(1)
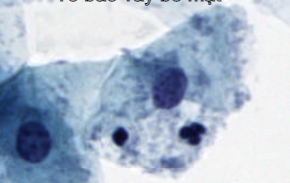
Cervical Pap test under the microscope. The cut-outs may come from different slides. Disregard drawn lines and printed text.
Seen here: intermediate squamous cell(s) (category: normal cellular component).
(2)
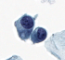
Interpretation: high-grade squamous intraepithelial lesion (HSIL).
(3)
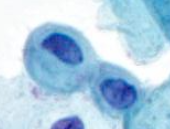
Interpretation: atypical squamous cells, cannot exclude HSIL (ASC-H).
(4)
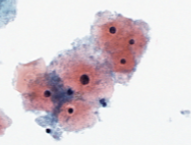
Interpretation: shift in flora suggestive of bacterial vaginosis.